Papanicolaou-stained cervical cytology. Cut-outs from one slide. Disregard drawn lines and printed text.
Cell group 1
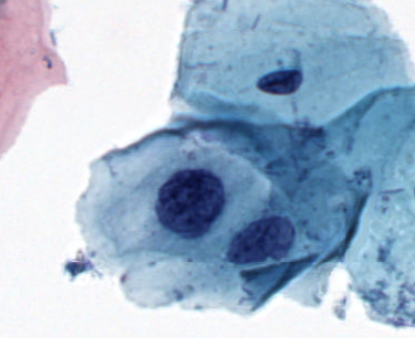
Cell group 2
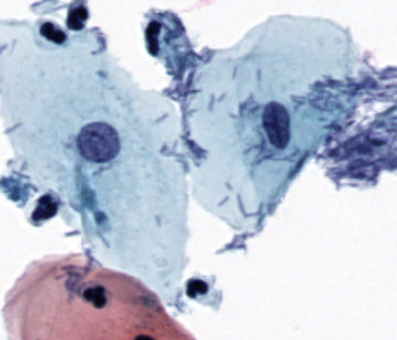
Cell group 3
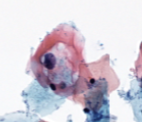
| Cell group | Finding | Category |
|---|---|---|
| 1 | ASC-US | epithelial cell abnormality, squamous |
| 2 | intermediate squamous cell(s) | normal cellular component |
| 3 | LSIL | epithelial cell abnormality, squamous |